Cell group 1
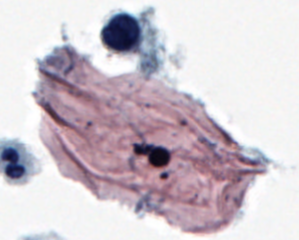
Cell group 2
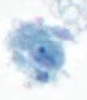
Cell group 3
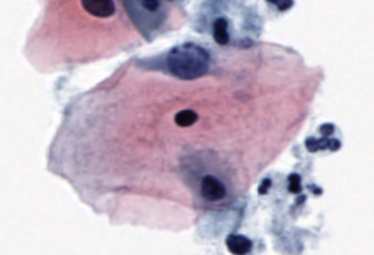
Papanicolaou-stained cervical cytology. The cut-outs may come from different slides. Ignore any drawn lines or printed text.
Cell group 1: superficial squamous cell(s)
Cell group 2: Trichomonas vaginalis
Cell group 3: superficial squamous cell(s)